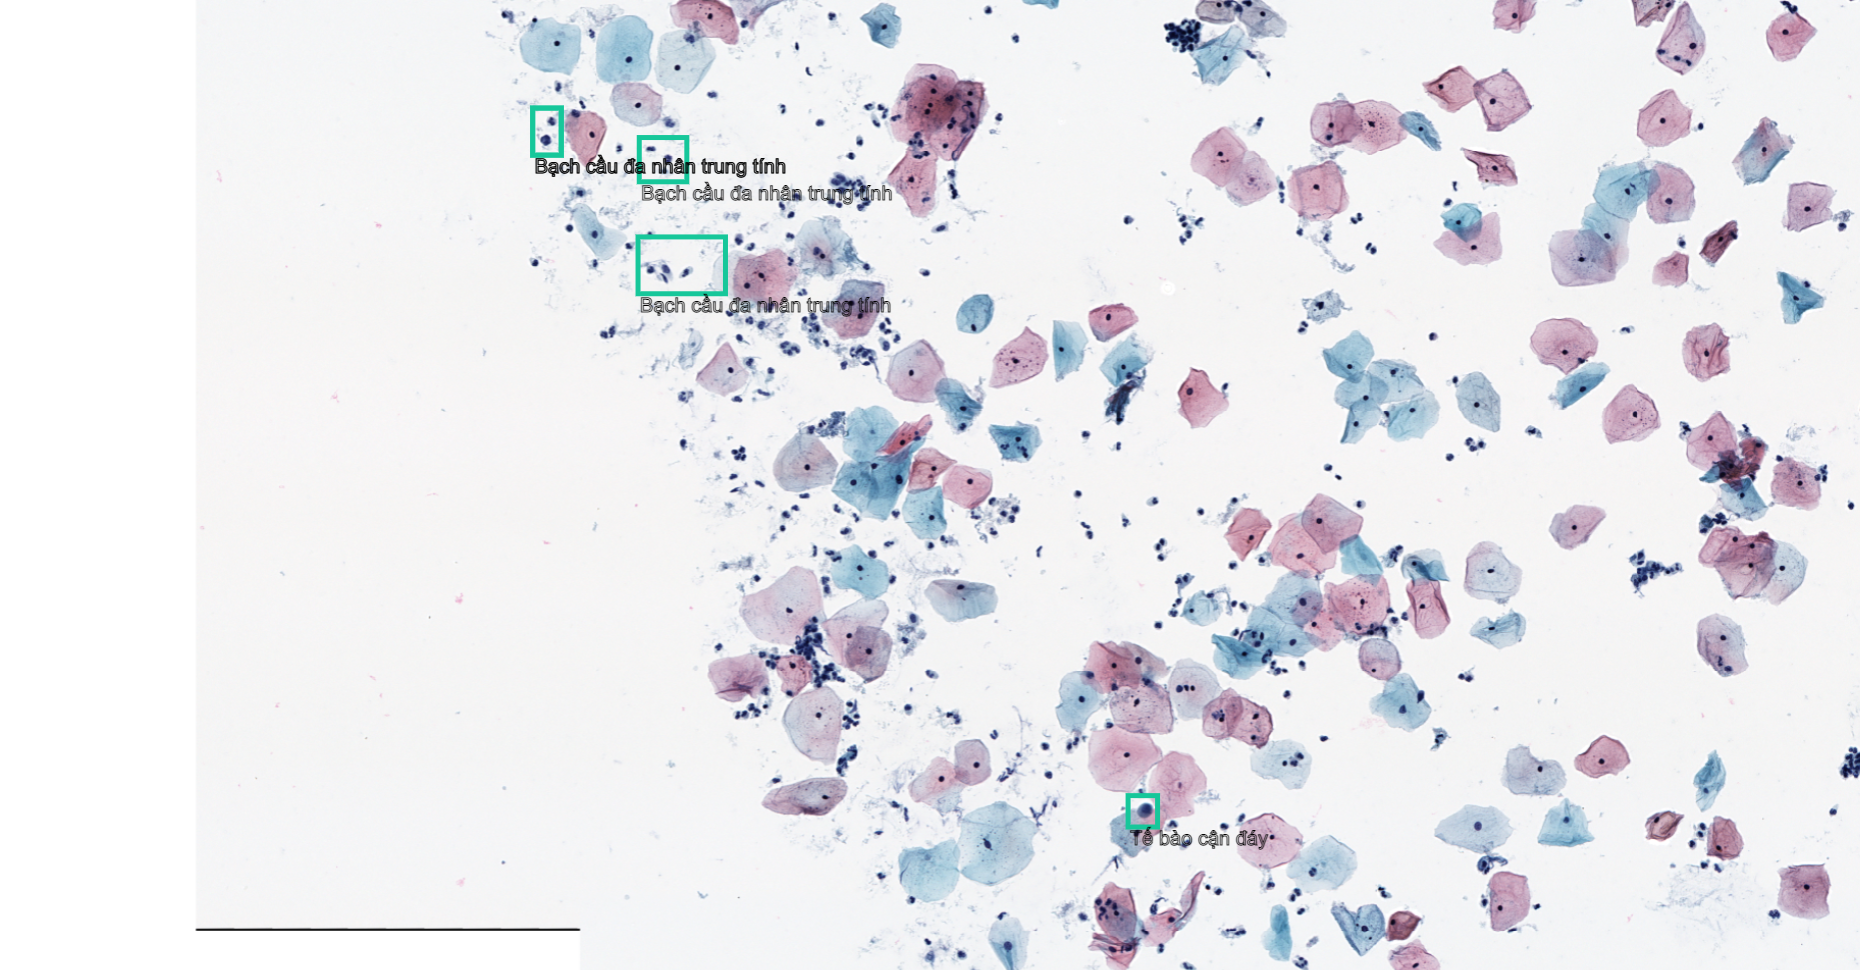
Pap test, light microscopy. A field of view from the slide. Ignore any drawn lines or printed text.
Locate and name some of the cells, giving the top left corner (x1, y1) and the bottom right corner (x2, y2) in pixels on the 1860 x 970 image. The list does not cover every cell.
Polymorphonuclear neutrophil(s) at x1=638, y1=237, x2=725, y2=294
Polymorphonuclear neutrophil(s) at x1=639, y1=138, x2=687, y2=182
Polymorphonuclear neutrophil(s) at x1=730, y1=688, x2=785, y2=743
Polymorphonuclear neutrophil(s) at x1=976, y1=490, x2=1028, y2=545
Polymorphonuclear neutrophil(s) at x1=1114, y1=483, x2=1191, y2=560
Polymorphonuclear neutrophil(s) at x1=1134, y1=184, x2=1224, y2=259
Polymorphonuclear neutrophil(s) at x1=1257, y1=648, x2=1311, y2=709
Polymorphonuclear neutrophil(s) at x1=1439, y1=422, x2=1516, y2=500